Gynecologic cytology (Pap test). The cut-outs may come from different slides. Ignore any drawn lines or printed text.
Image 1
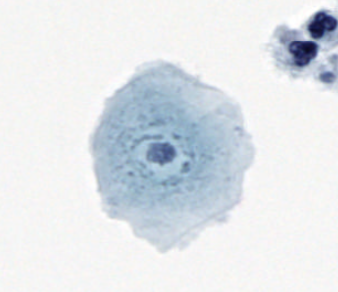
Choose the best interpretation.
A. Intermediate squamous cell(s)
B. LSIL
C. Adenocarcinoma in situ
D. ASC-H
A. Intermediate squamous cell(s)
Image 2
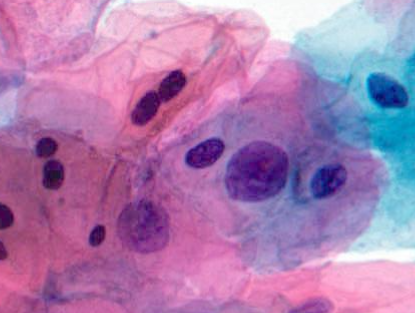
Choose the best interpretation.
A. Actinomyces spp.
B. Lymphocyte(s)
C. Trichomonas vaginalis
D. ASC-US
D. ASC-US
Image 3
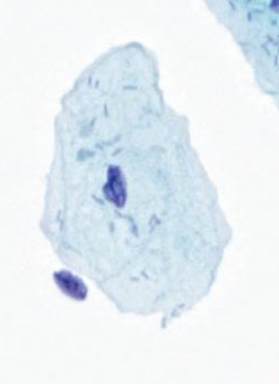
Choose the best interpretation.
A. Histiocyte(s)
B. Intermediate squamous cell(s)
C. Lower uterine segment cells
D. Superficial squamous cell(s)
B. Intermediate squamous cell(s)